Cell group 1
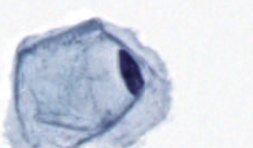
Cervical Pap test under the microscope.
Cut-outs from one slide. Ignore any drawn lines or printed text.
The finding here is intermediate squamous cell(s).
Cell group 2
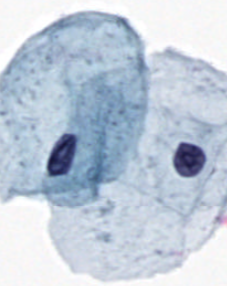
Read as intermediate squamous cell(s).
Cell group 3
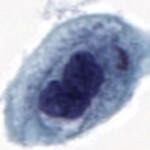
Interpretation: LSIL.
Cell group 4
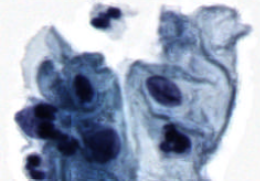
Intermediate squamous cell(s).